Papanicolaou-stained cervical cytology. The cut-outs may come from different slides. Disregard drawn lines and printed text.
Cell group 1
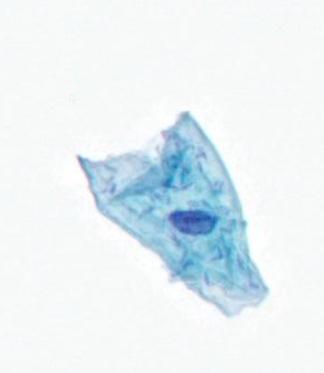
Finding: intermediate squamous cell(s)
Category: normal cellular component
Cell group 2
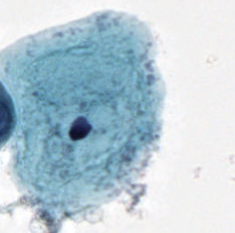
Finding: superficial squamous cell(s)
Category: normal cellular component